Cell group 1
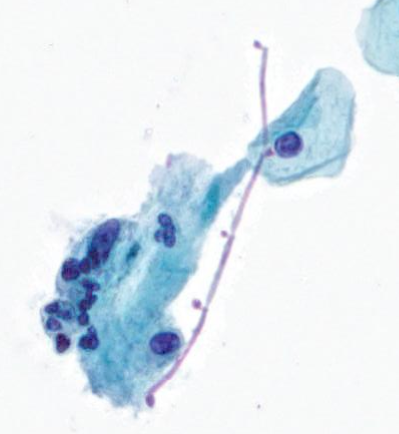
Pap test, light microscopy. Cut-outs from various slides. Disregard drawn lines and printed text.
{"finding": "Candida spp.", "category": "organism"}
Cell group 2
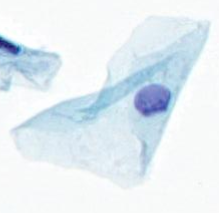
{"finding": "ASC-US", "category": "epithelial cell abnormality, squamous"}
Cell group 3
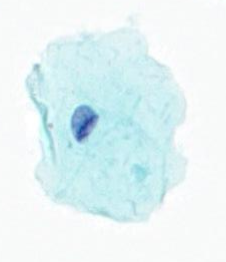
{"finding": "intermediate squamous cell(s)", "category": "normal cellular component"}
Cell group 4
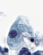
{"finding": "intermediate squamous cell(s)", "category": "normal cellular component"}
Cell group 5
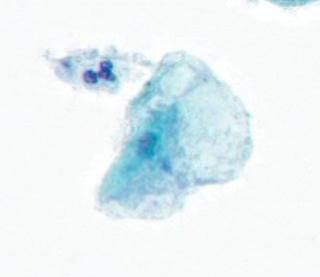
{"finding": "Trichomonas vaginalis", "category": "organism"}
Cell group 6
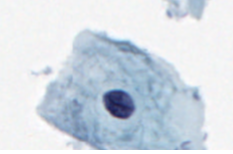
{"finding": "intermediate squamous cell(s)", "category": "normal cellular component"}
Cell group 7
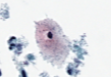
{"finding": "superficial squamous cell(s)", "category": "normal cellular component"}
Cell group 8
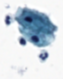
{"finding": "Gardnerella vaginalis", "category": "organism"}